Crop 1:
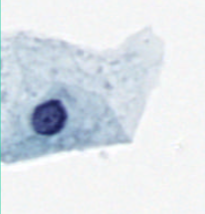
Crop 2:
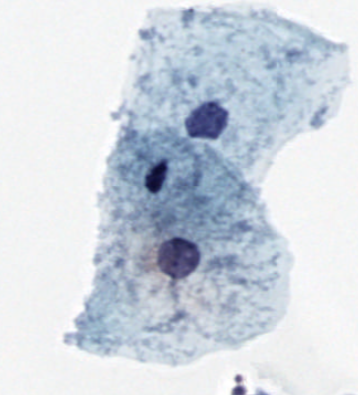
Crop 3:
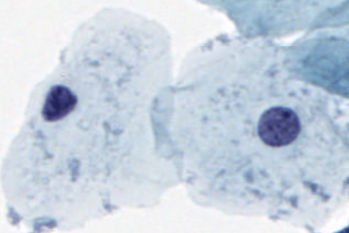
Gynecologic cytology (Pap test).
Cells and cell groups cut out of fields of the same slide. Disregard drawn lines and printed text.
Crop 1: intermediate squamous cell(s)
Crop 2: intermediate squamous cell(s)
Crop 3: intermediate squamous cell(s)